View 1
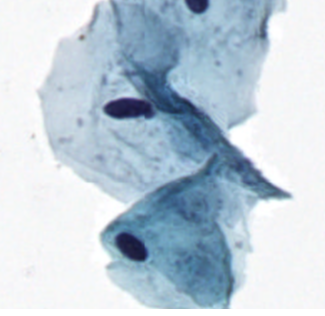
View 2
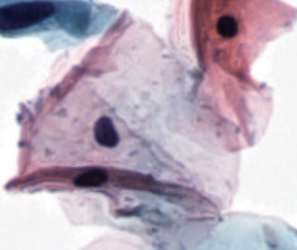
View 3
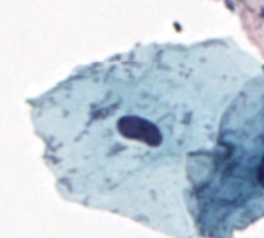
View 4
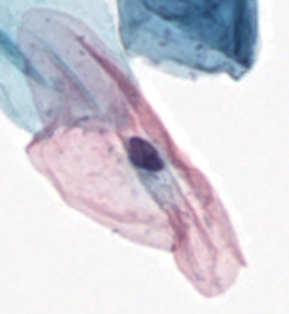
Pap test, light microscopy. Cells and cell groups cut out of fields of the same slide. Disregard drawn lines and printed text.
View 1: superficial squamous cell(s)
View 2: superficial squamous cell(s)
View 3: superficial squamous cell(s)
View 4: superficial squamous cell(s)